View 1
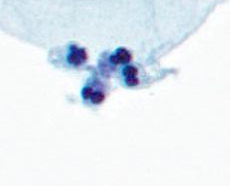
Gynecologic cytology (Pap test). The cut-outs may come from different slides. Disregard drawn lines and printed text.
Interpretation: neutrophil(s).
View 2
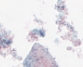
The finding here is Trichomonas vaginalis.
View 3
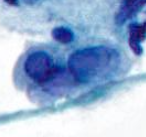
The finding here is HSV-infected cell(s).
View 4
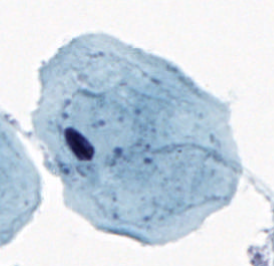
Interpretation: intermediate squamous cell(s).